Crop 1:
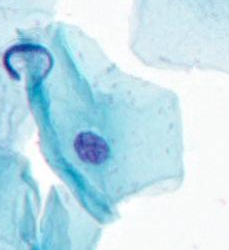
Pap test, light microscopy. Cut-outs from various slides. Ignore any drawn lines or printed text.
The finding here is intermediate squamous cell(s).
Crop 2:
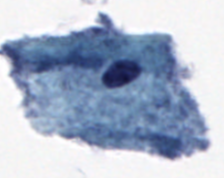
Gardnerella vaginalis (shift in flora suggestive of bacterial vaginosis).
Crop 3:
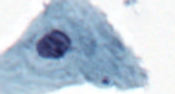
Interpretation: intermediate squamous cell(s).
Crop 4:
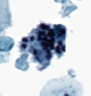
The finding here is neutrophil(s).